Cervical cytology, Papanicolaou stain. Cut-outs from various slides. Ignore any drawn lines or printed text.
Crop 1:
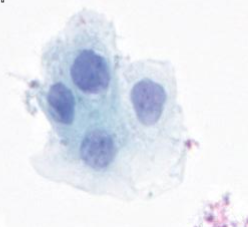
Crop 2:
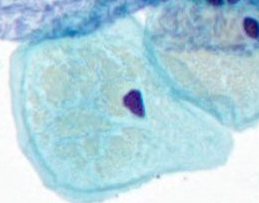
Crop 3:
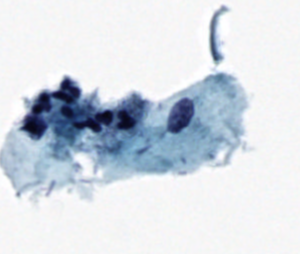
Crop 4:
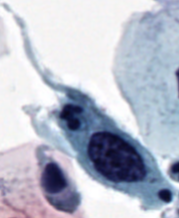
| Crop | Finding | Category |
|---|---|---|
| 1 | LSIL | epithelial cell abnormality, squamous |
| 2 | superficial squamous cell(s) | normal cellular component |
| 3 | intermediate squamous cell(s) | normal cellular component |
| 4 | HSIL | epithelial cell abnormality, squamous |